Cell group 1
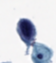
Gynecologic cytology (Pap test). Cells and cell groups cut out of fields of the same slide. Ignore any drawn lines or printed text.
This shows ASC-H.
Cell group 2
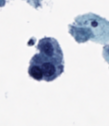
This shows ASC-H.
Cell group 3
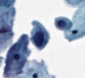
Seen here: ASC-H (category: epithelial cell abnormality, squamous).
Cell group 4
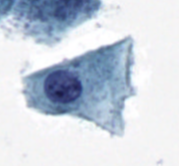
This shows intermediate squamous cell(s).
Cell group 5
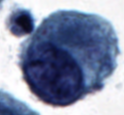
Interpretation: ASC-H.